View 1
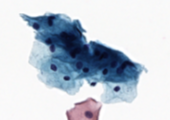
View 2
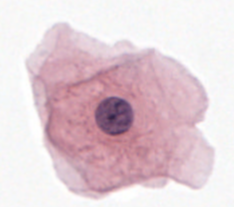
Pap test, light microscopy.
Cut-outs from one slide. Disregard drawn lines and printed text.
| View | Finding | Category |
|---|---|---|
| 1 | ASC-US | epithelial cell abnormality, squamous |
| 2 | intermediate squamous cell(s) | normal cellular component |